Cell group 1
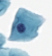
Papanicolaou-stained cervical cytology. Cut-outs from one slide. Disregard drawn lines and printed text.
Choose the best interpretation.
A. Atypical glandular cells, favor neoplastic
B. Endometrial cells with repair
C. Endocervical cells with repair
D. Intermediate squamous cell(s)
D. Intermediate squamous cell(s)
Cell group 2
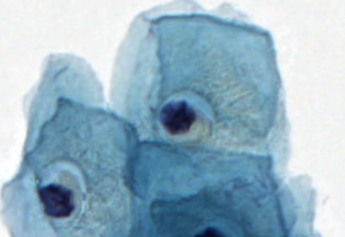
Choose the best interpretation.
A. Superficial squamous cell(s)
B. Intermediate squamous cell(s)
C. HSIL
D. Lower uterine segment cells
B. Intermediate squamous cell(s)
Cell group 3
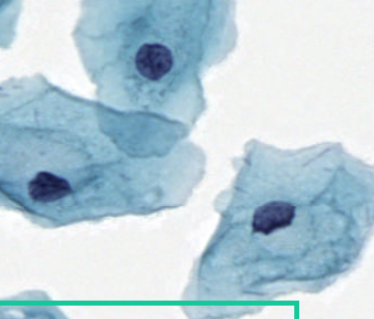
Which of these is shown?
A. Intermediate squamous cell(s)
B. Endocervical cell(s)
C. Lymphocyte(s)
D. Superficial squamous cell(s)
A. Intermediate squamous cell(s)